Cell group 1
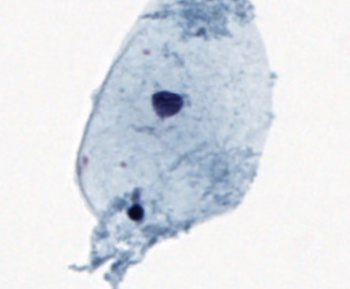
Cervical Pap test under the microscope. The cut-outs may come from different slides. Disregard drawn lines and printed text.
{"finding": "intermediate squamous cell(s)", "category": "normal cellular component"}
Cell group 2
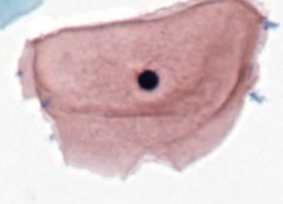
{"finding": "superficial squamous cell(s)", "category": "normal cellular component"}